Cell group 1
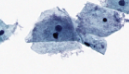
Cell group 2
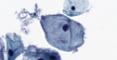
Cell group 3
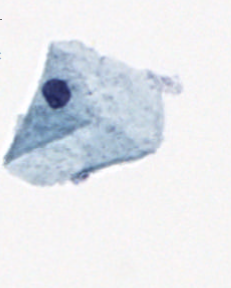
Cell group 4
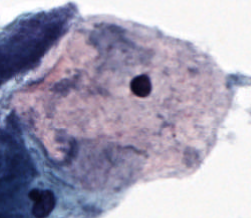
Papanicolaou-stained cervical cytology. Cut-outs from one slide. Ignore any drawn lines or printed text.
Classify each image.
Cell group 1: Gardnerella vaginalis (shift in flora suggestive of bacterial vaginosis)
Cell group 2: Gardnerella vaginalis (shift in flora suggestive of bacterial vaginosis)
Cell group 3: Gardnerella vaginalis (shift in flora suggestive of bacterial vaginosis)
Cell group 4: superficial squamous cell(s)